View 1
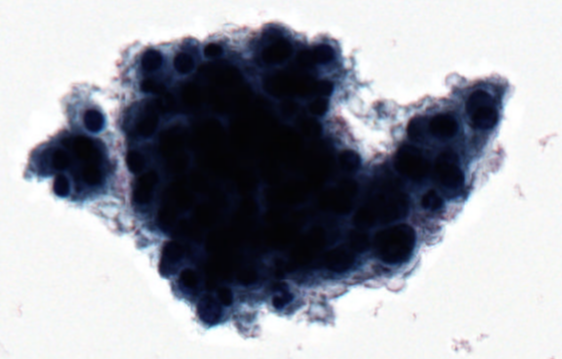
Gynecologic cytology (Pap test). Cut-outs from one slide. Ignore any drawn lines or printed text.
Read as atypical glandular cells, not otherwise specified (AGC-NOS).
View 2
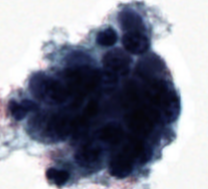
This shows endometrial adenocarcinoma.
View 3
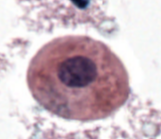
Squamous cell(s) with repair.
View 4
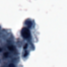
This shows endocervical cells with repair.